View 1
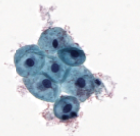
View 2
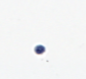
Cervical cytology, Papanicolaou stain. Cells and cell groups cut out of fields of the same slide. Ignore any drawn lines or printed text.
View 1: squamous metaplasia
View 2: neutrophil(s)